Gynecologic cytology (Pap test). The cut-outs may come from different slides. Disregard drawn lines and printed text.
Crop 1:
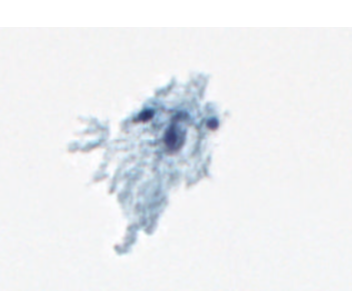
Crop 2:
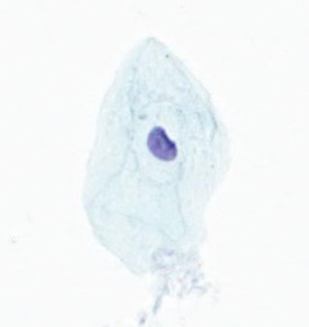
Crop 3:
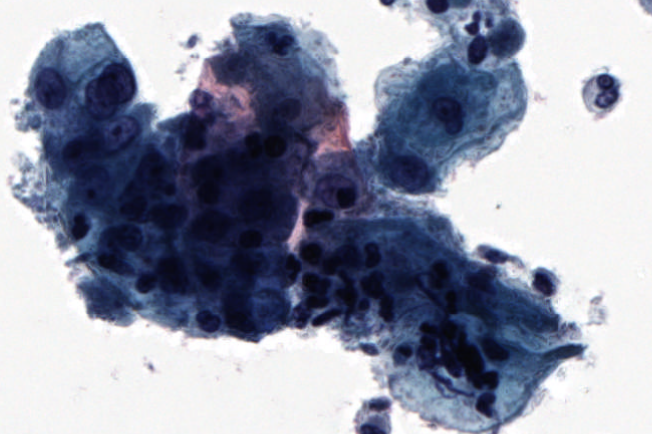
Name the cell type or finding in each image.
Crop 1: Trichomonas vaginalis
Crop 2: intermediate squamous cell(s)
Crop 3: ASC-US